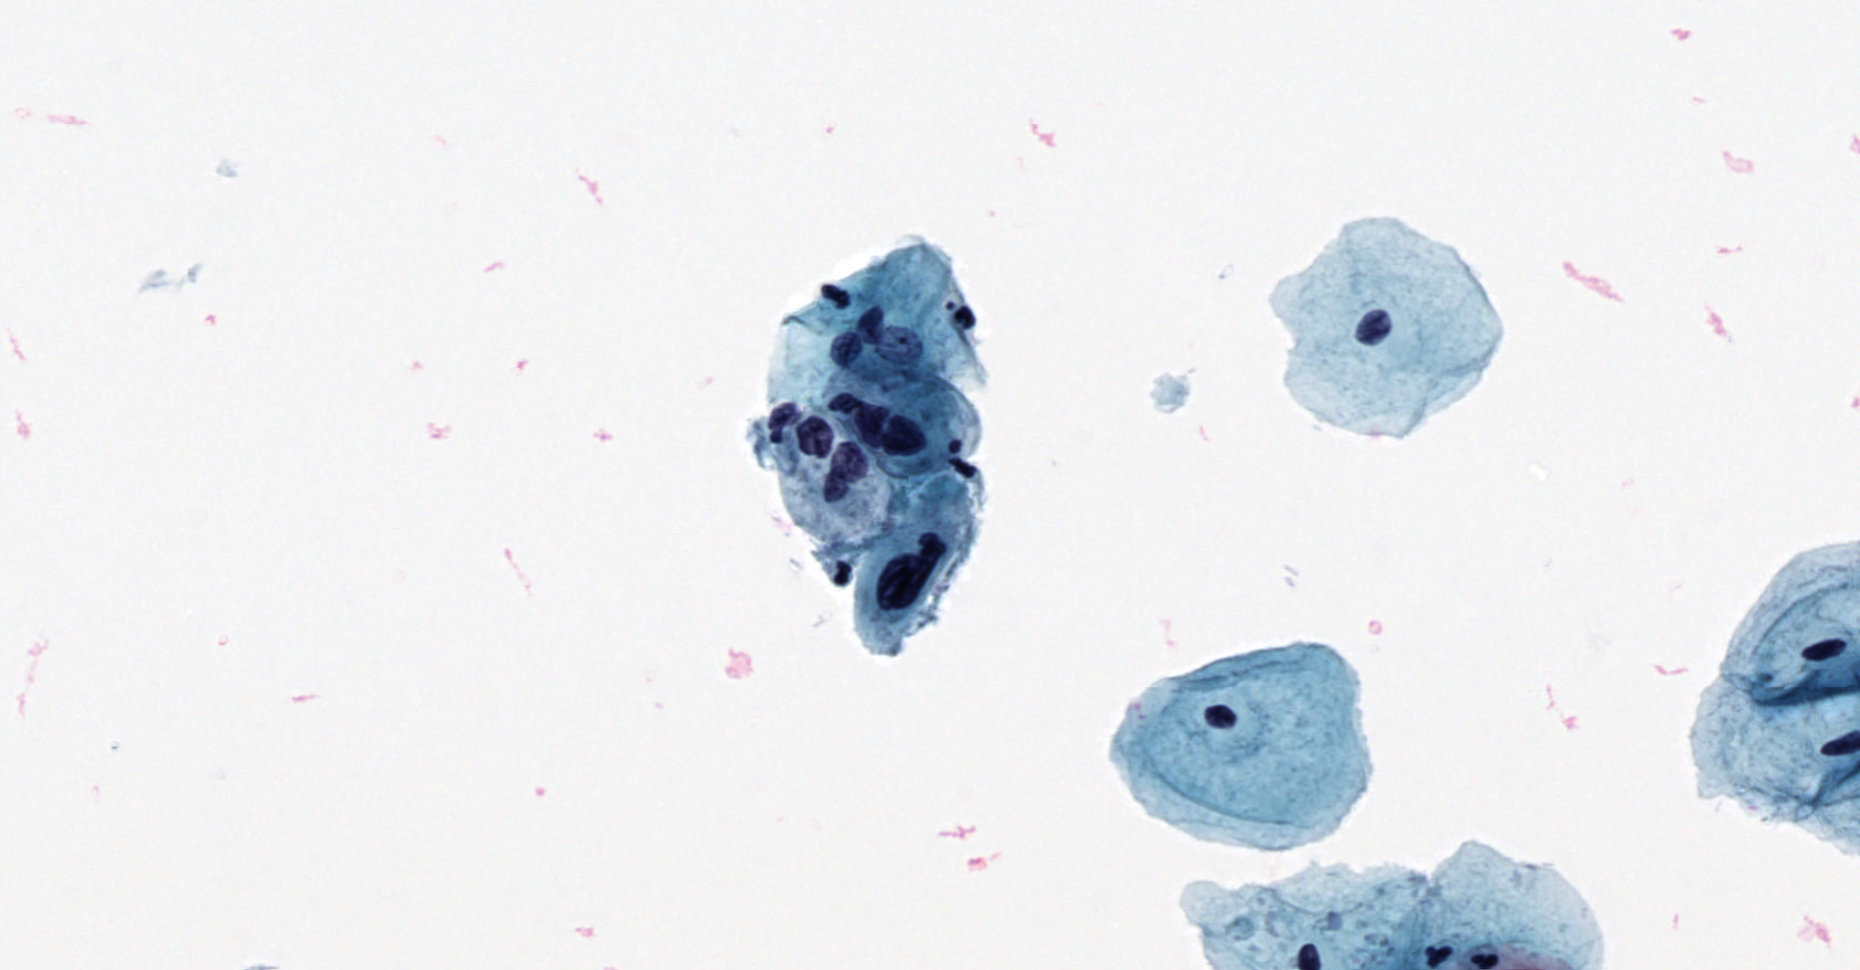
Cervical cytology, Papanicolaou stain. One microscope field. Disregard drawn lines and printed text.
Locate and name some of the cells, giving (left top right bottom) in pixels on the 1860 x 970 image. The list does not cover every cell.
- (761 367 1103 751): ASC-H
- (1090 635 1370 904): intermediate squamous cell(s)
- (1191 147 1595 499): intermediate squamous cell(s)
- (1646 541 1860 834): intermediate squamous cell(s)